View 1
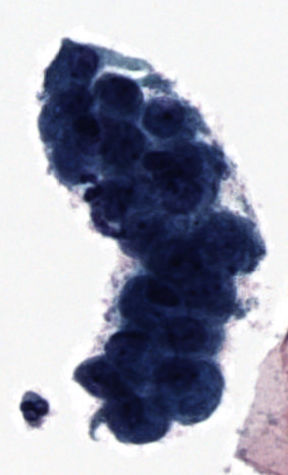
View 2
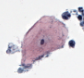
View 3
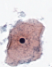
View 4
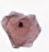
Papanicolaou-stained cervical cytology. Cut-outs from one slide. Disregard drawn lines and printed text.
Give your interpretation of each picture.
View 1: endocervical cells with repair
View 2: superficial squamous cell(s)
View 3: superficial squamous cell(s)
View 4: superficial squamous cell(s)